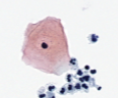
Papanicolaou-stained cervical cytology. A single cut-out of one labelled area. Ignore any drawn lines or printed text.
Interpretation: superficial squamous cell(s).